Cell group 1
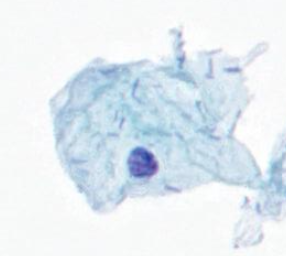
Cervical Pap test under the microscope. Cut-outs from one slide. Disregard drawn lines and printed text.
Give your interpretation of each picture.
Interpretation: intermediate squamous cell(s).
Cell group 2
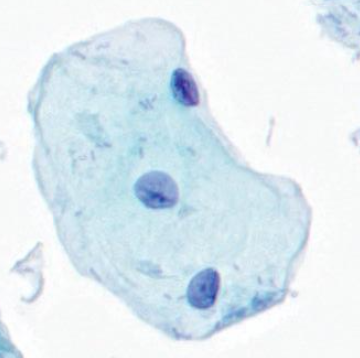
Intermediate squamous cell(s).
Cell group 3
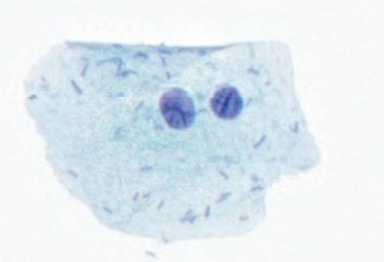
Read as intermediate squamous cell(s).
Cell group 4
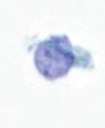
Interpretation: lymphocyte(s).